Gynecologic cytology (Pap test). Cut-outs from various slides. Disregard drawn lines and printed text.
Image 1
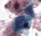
Finding: atypical squamous cells, cannot exclude HSIL (ASC-H)
Category: epithelial cell abnormality, squamous
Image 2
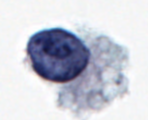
Finding: endometrial cells
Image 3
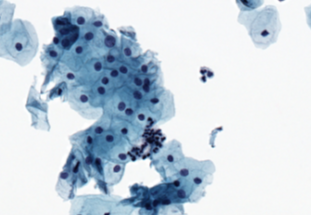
Finding: intermediate squamous cell(s)
Category: normal cellular component
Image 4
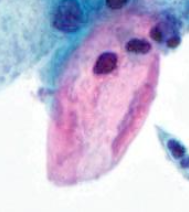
Finding: superficial squamous cell(s)
Category: normal cellular component